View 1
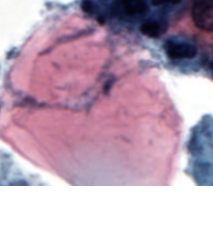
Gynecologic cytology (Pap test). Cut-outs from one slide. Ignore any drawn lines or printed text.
Finding: superficial squamous cell(s)
Category: normal cellular component
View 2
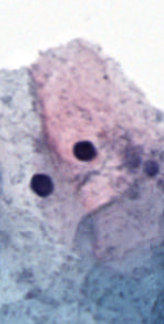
Finding: superficial squamous cell(s)
Category: normal cellular component
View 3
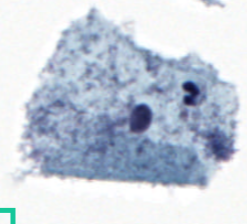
Finding: shift in flora suggestive of bacterial vaginosis
Category: organism
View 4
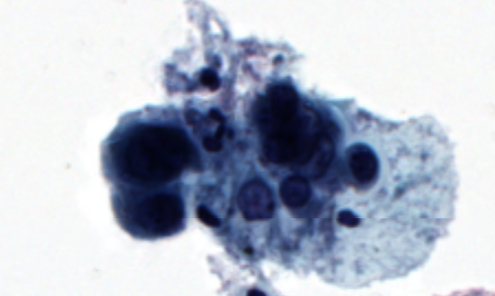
Finding: HSIL
Category: epithelial cell abnormality, squamous
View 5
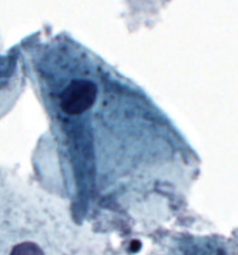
Finding: intermediate squamous cell(s)
Category: normal cellular component